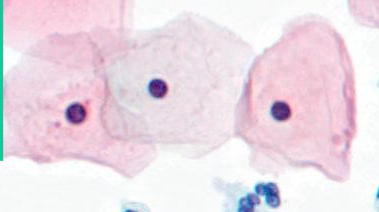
Cervical Pap test under the microscope.
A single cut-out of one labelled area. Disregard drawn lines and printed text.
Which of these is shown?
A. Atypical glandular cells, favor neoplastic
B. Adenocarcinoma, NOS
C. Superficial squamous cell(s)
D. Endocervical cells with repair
C. Superficial squamous cell(s)